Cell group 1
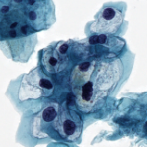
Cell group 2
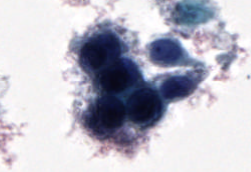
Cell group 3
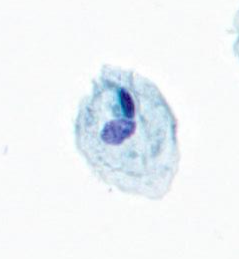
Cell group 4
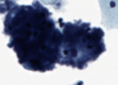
Cervical Pap test under the microscope.
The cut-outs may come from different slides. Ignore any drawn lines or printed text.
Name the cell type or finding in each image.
Cell group 1: low-grade squamous intraepithelial lesion (LSIL)
Cell group 2: high-grade squamous intraepithelial lesion (HSIL)
Cell group 3: Gardnerella vaginalis (shift in flora suggestive of bacterial vaginosis)
Cell group 4: Gardnerella vaginalis (shift in flora suggestive of bacterial vaginosis)